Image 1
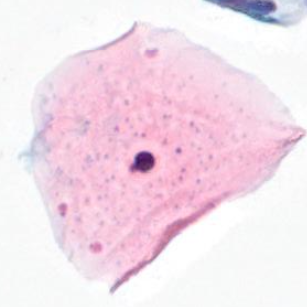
Papanicolaou-stained cervical cytology.
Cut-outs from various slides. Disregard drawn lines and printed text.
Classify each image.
Seen here: superficial squamous cell(s) (category: normal cellular component).
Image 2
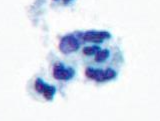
This shows neutrophil(s).